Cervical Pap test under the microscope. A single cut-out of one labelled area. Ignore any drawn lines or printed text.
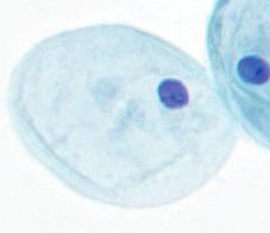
Read as intermediate squamous cell(s).